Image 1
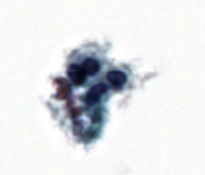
Cervical Pap test under the microscope.
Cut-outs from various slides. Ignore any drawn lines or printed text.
Interpretation: polymorphonuclear neutrophil(s).
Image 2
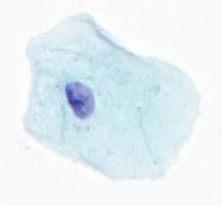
This shows intermediate squamous cell(s).
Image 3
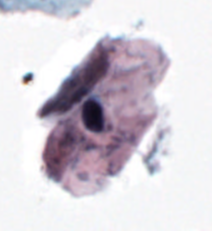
This shows superficial squamous cell(s).
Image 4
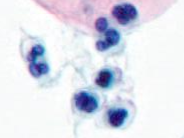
Read as polymorphonuclear neutrophil(s).
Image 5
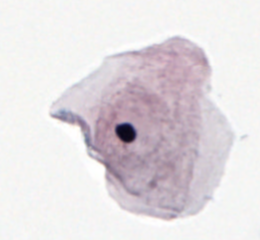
Seen here: superficial squamous cell(s) (category: normal cellular component).